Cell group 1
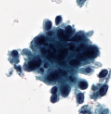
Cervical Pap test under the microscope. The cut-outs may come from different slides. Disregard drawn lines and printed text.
Read as adenocarcinoma, NOS.
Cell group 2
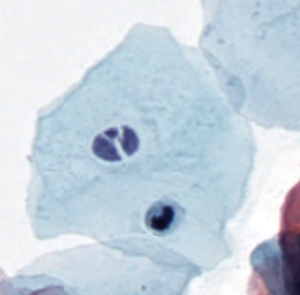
This shows intermediate squamous cell(s).
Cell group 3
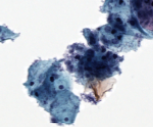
Read as Gardnerella vaginalis.
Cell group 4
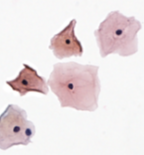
The finding here is superficial squamous cell(s).
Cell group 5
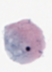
Interpretation: superficial squamous cell(s).